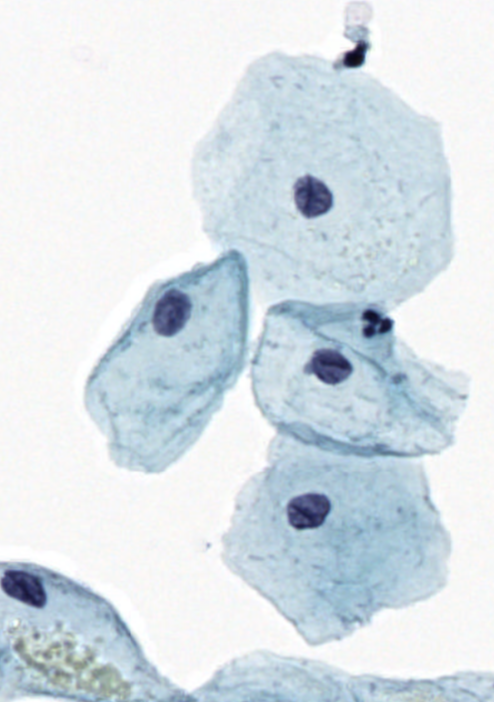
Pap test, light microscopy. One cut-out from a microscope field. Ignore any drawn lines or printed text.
The finding here is intermediate squamous cell(s).